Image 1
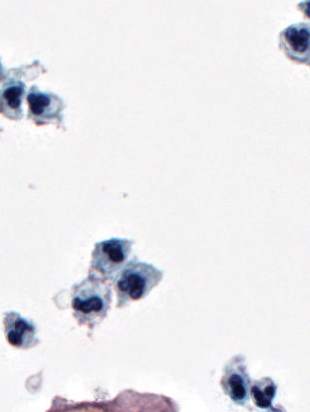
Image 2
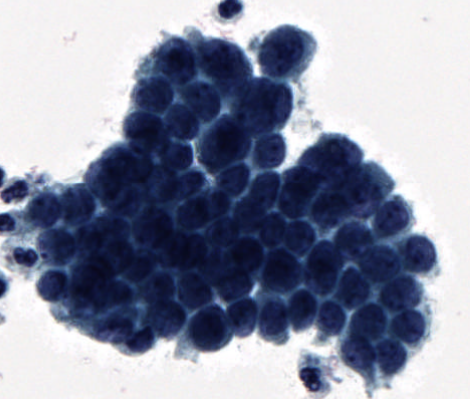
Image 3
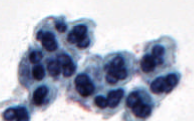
Gynecologic cytology (Pap test).
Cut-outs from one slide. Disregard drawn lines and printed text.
Image 1: polymorphonuclear neutrophil(s)
Image 2: endocervical glandular cell(s)
Image 3: polymorphonuclear neutrophil(s)